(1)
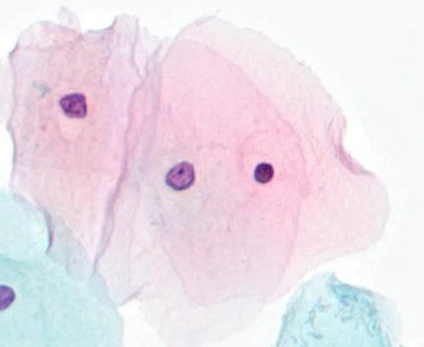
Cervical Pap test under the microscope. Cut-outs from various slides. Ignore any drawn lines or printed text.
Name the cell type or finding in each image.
Read as superficial squamous cell(s).
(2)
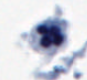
Interpretation: polymorphonuclear neutrophil(s).